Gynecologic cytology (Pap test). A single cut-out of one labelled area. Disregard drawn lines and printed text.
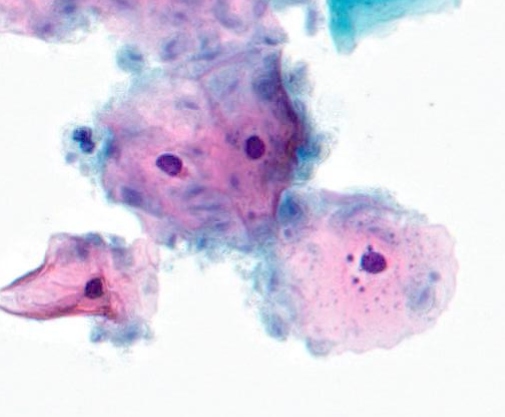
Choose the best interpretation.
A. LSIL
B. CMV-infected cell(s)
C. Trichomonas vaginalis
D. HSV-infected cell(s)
C. Trichomonas vaginalis